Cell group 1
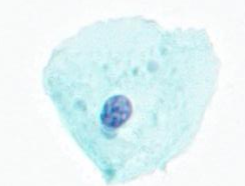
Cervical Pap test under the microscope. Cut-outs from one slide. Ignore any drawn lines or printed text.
Interpretation: intermediate squamous cell(s).
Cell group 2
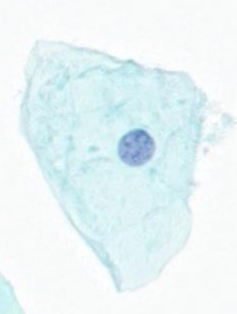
Read as intermediate squamous cell(s).
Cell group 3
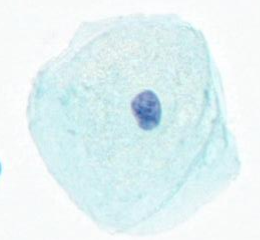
Interpretation: intermediate squamous cell(s).
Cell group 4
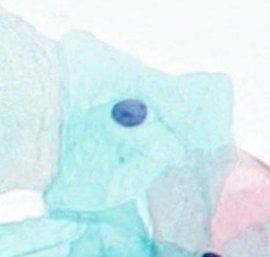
Seen here: intermediate squamous cell(s) (category: normal cellular component).